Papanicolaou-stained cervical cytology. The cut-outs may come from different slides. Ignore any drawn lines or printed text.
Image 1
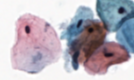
Finding: superficial squamous cell(s)
Category: normal cellular component
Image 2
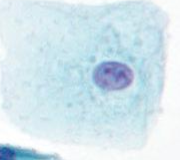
Finding: intermediate squamous cell(s)
Category: normal cellular component
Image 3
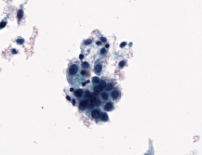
Finding: HSIL
Category: epithelial cell abnormality, squamous